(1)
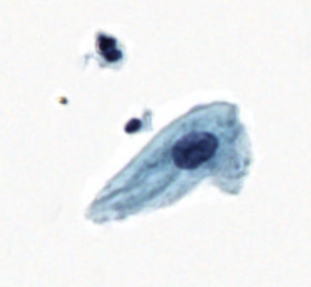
Cervical cytology, Papanicolaou stain.
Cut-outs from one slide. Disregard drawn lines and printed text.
{"finding": "intermediate squamous cell(s)", "category": "normal cellular component"}
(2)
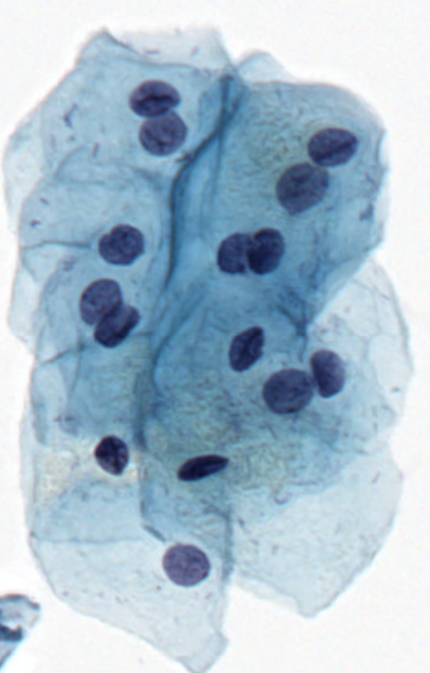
{"finding": "intermediate squamous cell(s)", "category": "normal cellular component"}